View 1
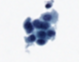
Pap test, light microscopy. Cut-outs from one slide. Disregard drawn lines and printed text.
This shows endocervical glandular cell(s).
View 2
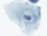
The finding here is squamous cell(s) with a perinuclear halo.
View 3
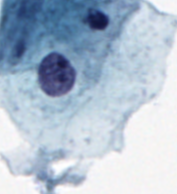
Interpretation: intermediate squamous cell(s).
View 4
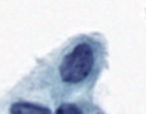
Squamous cell(s) with repair. Category: non-neoplastic finding.
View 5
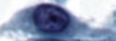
The finding here is squamous metaplasia.
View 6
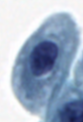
Parabasal cell(s). Category: normal cellular component.